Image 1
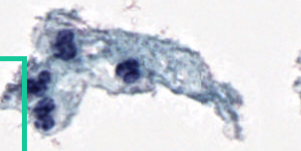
Cervical Pap test under the microscope.
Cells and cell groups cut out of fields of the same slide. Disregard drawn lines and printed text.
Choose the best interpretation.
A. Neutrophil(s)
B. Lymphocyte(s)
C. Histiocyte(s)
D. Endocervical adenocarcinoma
A. Neutrophil(s)
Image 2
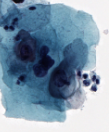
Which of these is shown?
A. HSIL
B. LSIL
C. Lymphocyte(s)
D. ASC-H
B. LSIL